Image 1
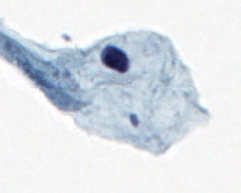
Cervical Pap test under the microscope.
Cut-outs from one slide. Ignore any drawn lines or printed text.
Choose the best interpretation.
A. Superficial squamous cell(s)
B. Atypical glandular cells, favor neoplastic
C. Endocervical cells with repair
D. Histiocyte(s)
A. Superficial squamous cell(s)
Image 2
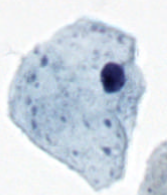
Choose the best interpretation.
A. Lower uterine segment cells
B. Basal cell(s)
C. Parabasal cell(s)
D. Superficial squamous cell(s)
D. Superficial squamous cell(s)
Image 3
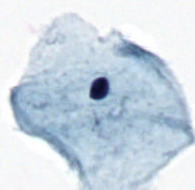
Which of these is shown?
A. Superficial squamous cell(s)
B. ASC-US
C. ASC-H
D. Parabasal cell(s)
A. Superficial squamous cell(s)